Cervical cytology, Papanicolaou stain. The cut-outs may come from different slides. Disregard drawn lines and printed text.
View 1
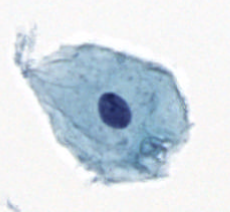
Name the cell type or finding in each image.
Seen here: intermediate squamous cell(s) (category: normal cellular component).
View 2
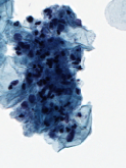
This shows neutrophil(s).
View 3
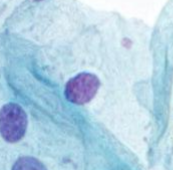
This shows intermediate squamous cell(s).
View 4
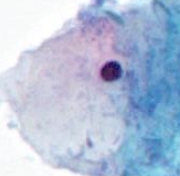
This shows superficial squamous cell(s).
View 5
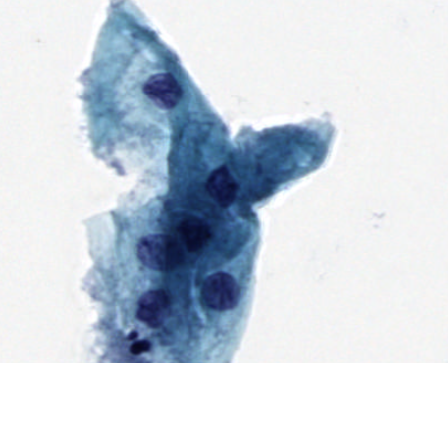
Intermediate squamous cell(s). Category: normal cellular component.